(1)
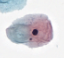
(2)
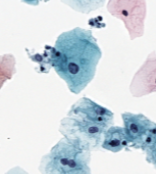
Cervical Pap test under the microscope.
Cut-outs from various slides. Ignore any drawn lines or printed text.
Image 1: superficial squamous cell(s)
Image 2: intermediate squamous cell(s)